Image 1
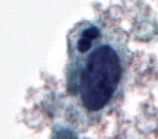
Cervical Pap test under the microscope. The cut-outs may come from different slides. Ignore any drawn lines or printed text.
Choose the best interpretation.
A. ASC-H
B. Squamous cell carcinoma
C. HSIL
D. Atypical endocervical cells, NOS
C. HSIL
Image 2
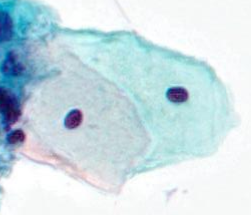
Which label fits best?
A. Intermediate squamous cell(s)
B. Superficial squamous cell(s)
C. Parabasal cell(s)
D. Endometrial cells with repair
B. Superficial squamous cell(s)
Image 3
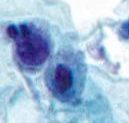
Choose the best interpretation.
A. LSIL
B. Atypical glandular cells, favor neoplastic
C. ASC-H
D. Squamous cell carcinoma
C. ASC-H